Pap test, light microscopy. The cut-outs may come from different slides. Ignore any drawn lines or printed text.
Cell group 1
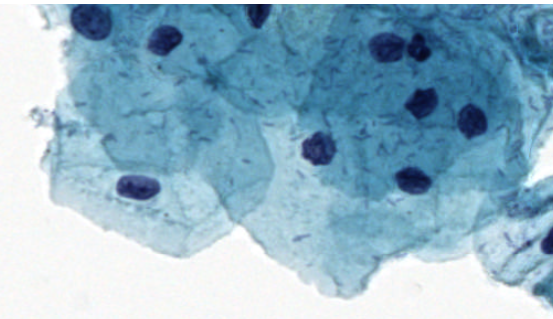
Finding: ASC-US
Category: epithelial cell abnormality, squamous
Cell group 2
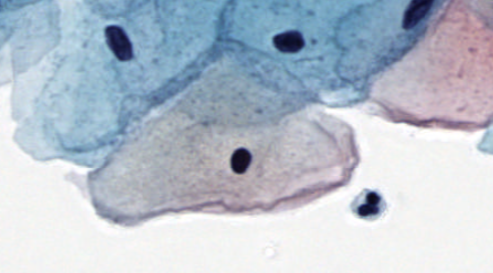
Finding: superficial squamous cell(s)
Category: normal cellular component